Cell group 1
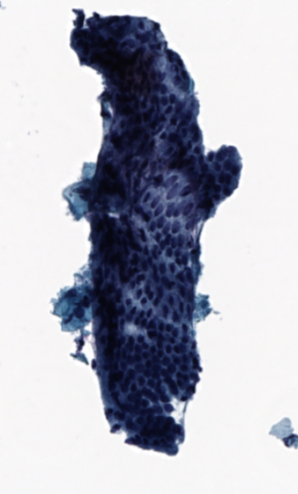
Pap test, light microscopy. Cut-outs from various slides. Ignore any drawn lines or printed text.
Endocervical glandular cell(s). Category: normal cellular component.
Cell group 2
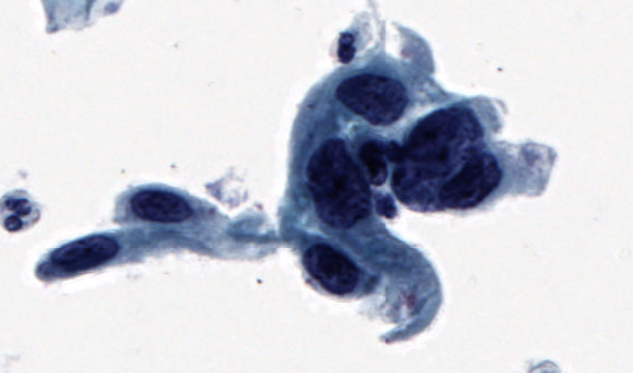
HSIL. Category: epithelial cell abnormality, squamous.